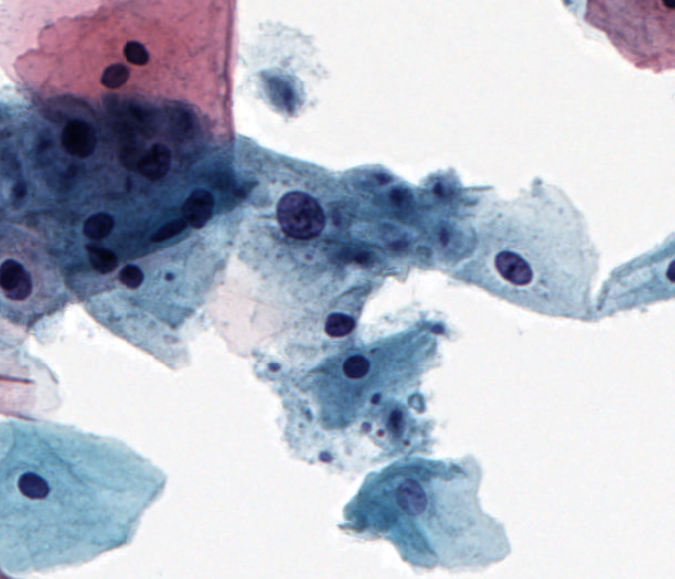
Pap test, light microscopy.
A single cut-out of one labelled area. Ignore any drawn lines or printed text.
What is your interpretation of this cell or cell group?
Seen here: Gardnerella vaginalis (shift in flora suggestive of bacterial vaginosis) (category: organism).